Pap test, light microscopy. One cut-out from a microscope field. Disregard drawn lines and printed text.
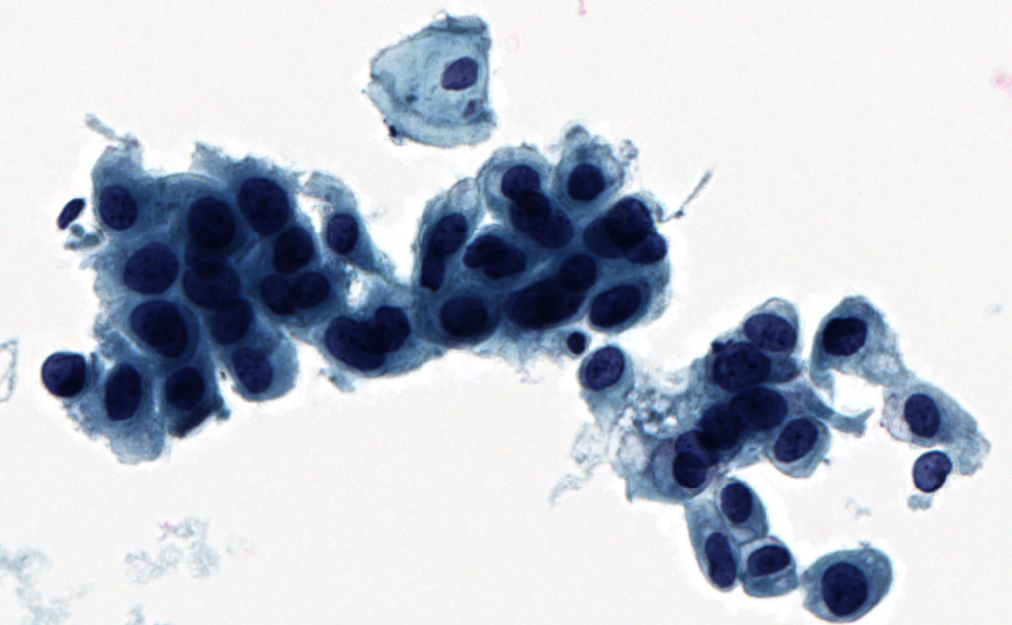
Seen here: squamous metaplasia (category: non-neoplastic finding).